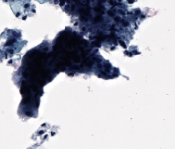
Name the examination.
Pap test, light microscopy.
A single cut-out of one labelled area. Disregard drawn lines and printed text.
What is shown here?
Read as atypical glandular cells, not otherwise specified (AGC-NOS).